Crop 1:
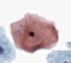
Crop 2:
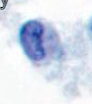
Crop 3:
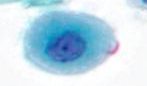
Gynecologic cytology (Pap test).
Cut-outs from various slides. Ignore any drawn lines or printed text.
Crop 1: superficial squamous cell(s)
Crop 2: histiocyte(s)
Crop 3: squamous metaplasia